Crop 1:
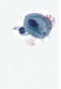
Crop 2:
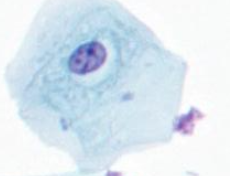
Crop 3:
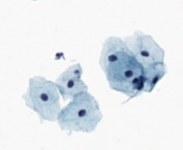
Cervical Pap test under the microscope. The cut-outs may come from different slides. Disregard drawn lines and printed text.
Crop 1: parabasal cell(s)
Crop 2: superficial squamous cell(s)
Crop 3: superficial squamous cell(s)